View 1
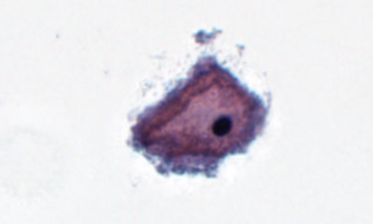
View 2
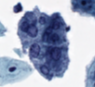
Pap test, light microscopy.
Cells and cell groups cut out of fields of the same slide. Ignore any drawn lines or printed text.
View 1: superficial squamous cell(s)
View 2: high-grade squamous intraepithelial lesion (HSIL)